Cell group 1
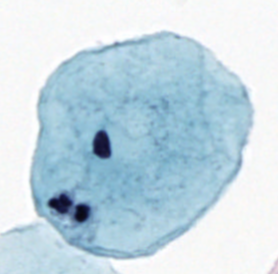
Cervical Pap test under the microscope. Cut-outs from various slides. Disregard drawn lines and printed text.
Seen here: superficial squamous cell(s) (category: normal cellular component).
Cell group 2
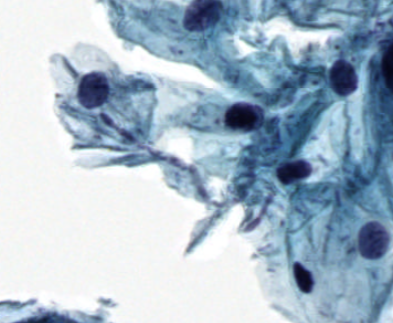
Read as Candida spp.
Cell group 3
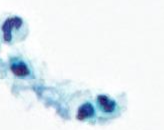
Read as neutrophil(s).
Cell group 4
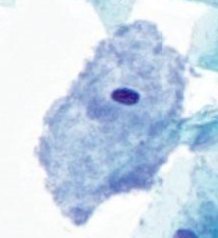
Shift in flora suggestive of bacterial vaginosis. Category: organism.
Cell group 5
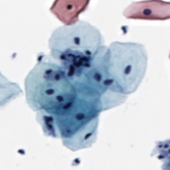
Superficial squamous cell(s). Category: normal cellular component.
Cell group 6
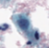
Read as squamous metaplasia.
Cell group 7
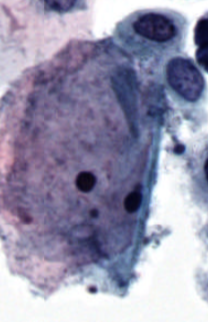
The finding here is superficial squamous cell(s).
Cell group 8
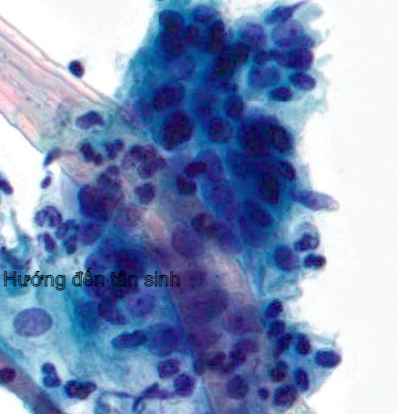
This shows atypical glandular cells, favor neoplastic.